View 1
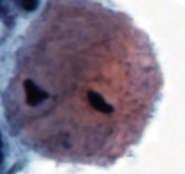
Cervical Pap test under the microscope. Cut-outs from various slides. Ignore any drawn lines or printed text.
The finding here is superficial squamous cell(s).
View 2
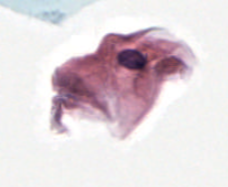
This shows intermediate squamous cell(s).
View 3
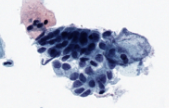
The finding here is endocervical cell(s).